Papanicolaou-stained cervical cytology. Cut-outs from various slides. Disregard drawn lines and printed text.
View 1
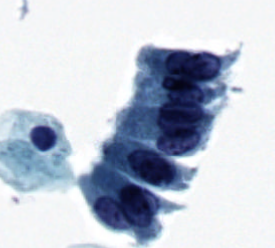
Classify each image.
Endocervical cell(s).
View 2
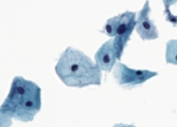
Intermediate squamous cell(s). Category: normal cellular component.
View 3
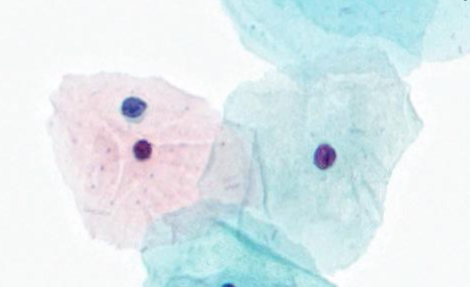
Superficial squamous cell(s). Category: normal cellular component.
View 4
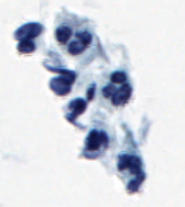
Neutrophil(s).
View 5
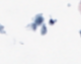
Read as Trichomonas vaginalis.